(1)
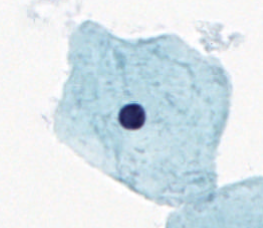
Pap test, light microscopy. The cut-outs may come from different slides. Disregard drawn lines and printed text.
Finding: superficial squamous cell(s)
Category: normal cellular component
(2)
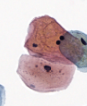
Finding: superficial squamous cell(s)
Category: normal cellular component
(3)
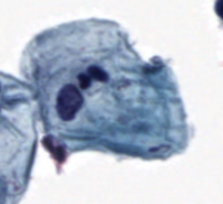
Finding: intermediate squamous cell(s)
Category: normal cellular component
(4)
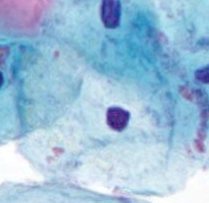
Finding: superficial squamous cell(s)
Category: normal cellular component
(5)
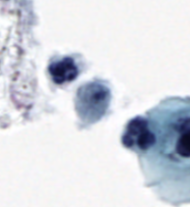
Finding: Trichomonas vaginalis
Category: organism
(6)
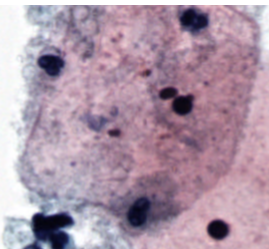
Finding: superficial squamous cell(s)
Category: normal cellular component